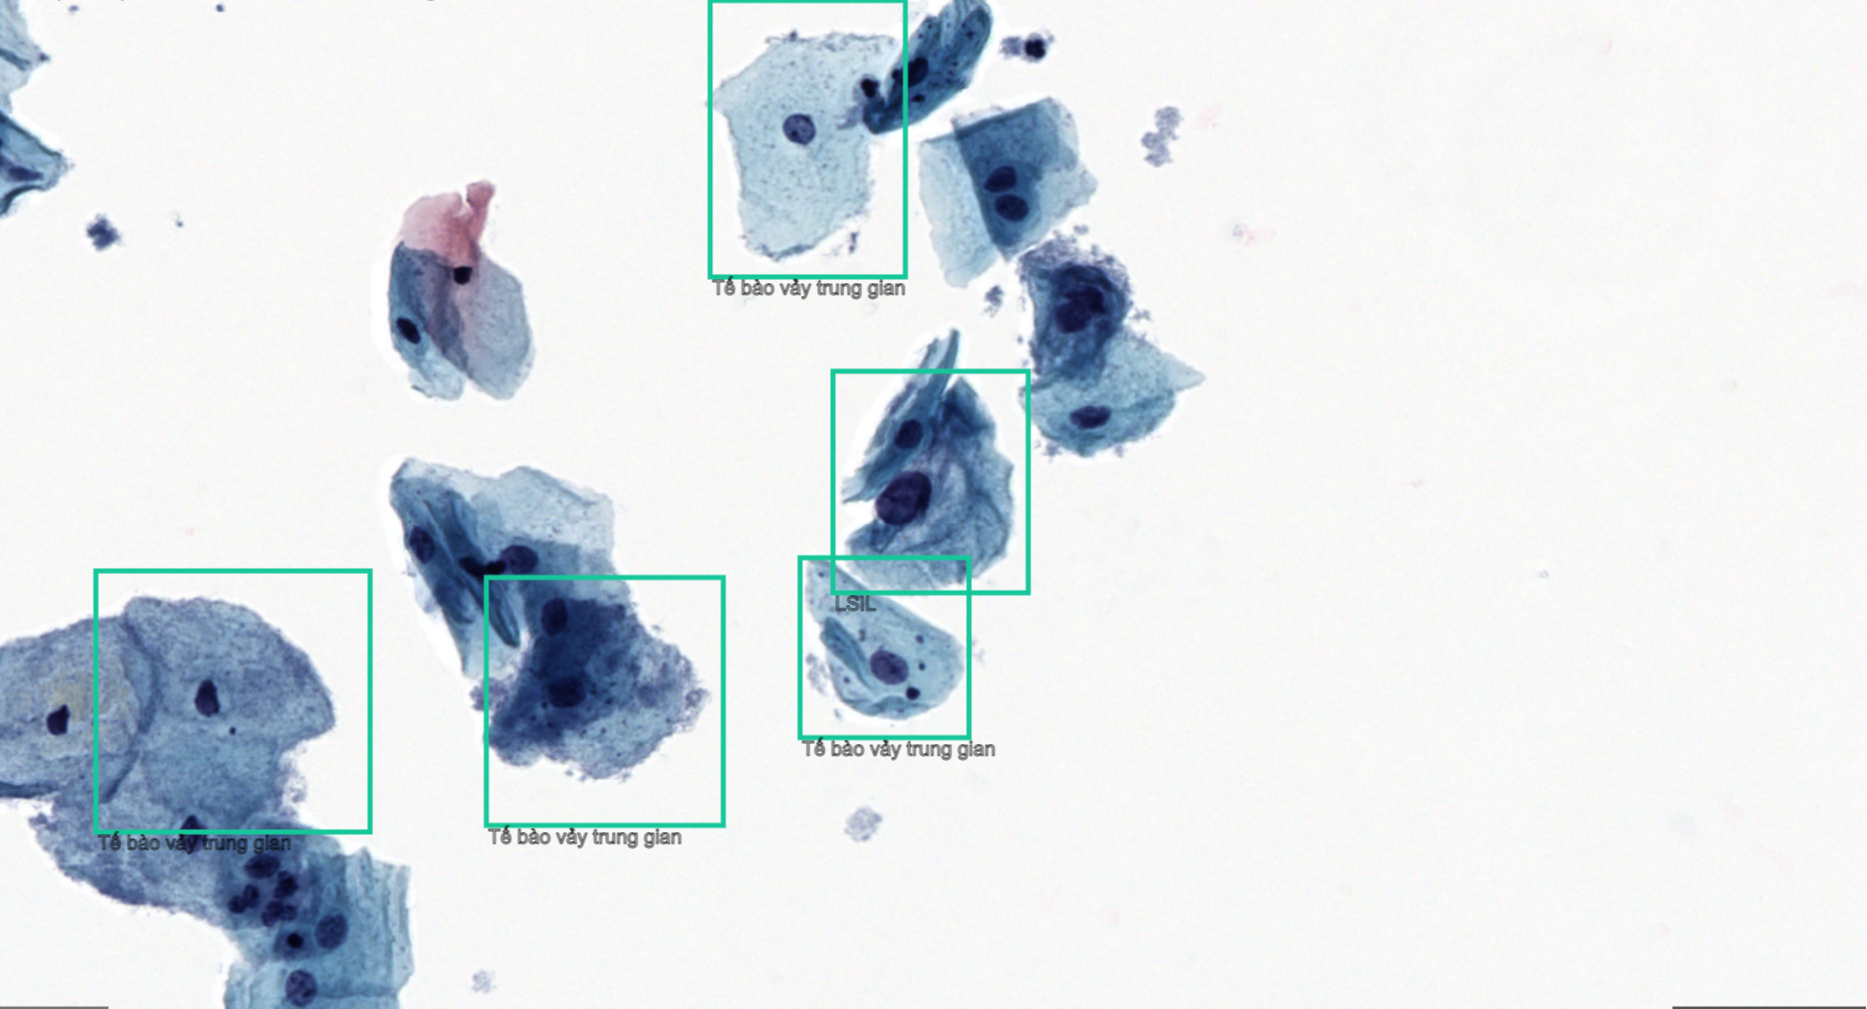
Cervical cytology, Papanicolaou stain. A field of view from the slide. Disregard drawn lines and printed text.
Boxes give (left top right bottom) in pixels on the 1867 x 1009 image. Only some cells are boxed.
- (96 571 371 832): superficial squamous cell(s)
- (388 201 570 407): intermediate squamous cell(s)
- (487 578 724 826): intermediate squamous cell(s)
- (711 1 906 277): intermediate squamous cell(s)
- (801 558 970 738): intermediate squamous cell(s)
- (1011 27 1057 73): polymorphonuclear neutrophil(s)